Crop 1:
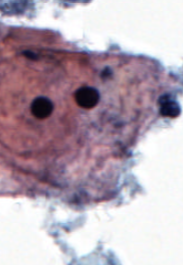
Papanicolaou-stained cervical cytology.
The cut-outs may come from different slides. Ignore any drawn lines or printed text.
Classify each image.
Superficial squamous cell(s). Category: normal cellular component.
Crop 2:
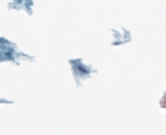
Seen here: Trichomonas vaginalis (category: organism).
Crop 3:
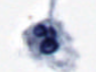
Interpretation: polymorphonuclear neutrophil(s).
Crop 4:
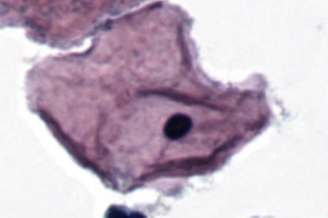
The finding here is superficial squamous cell(s).
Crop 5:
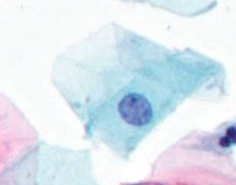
Read as intermediate squamous cell(s).
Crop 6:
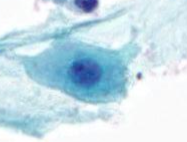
This shows squamous metaplasia.